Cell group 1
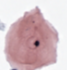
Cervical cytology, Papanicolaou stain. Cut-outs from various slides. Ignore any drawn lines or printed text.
{"finding": "superficial squamous cell(s)", "category": "normal cellular component"}
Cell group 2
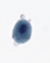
{"finding": "parabasal cell(s)", "category": "normal cellular component"}
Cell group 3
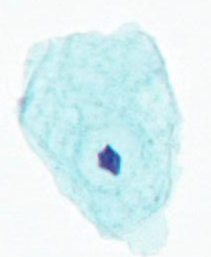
{"finding": "superficial squamous cell(s)", "category": "normal cellular component"}
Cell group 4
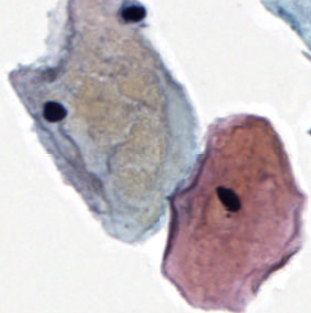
{"finding": "superficial squamous cell(s)", "category": "normal cellular component"}
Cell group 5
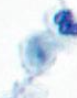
{"finding": "Trichomonas vaginalis", "category": "organism"}